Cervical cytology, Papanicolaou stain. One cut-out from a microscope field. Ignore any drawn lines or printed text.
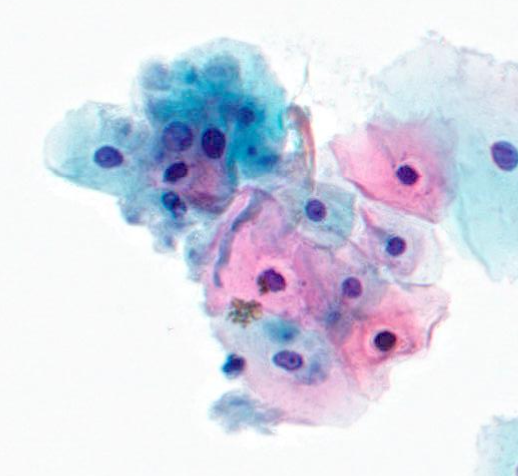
{"finding": "Trichomonas vaginalis", "category": "organism"}